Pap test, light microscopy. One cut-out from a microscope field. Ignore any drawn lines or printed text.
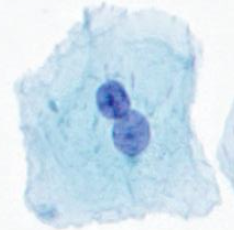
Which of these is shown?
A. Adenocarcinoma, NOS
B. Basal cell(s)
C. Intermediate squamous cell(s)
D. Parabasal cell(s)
C. Intermediate squamous cell(s)